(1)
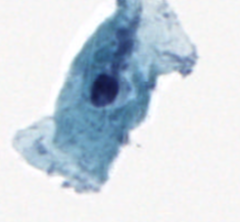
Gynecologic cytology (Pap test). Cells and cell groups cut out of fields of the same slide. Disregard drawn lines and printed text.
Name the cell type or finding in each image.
This shows intermediate squamous cell(s).
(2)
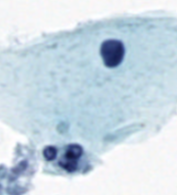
Superficial squamous cell(s).